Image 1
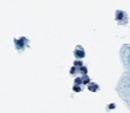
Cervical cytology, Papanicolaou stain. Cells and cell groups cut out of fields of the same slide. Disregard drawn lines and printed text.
Read as polymorphonuclear neutrophil(s).
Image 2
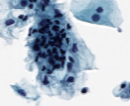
This shows polymorphonuclear neutrophil(s).
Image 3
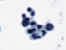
Read as polymorphonuclear neutrophil(s).